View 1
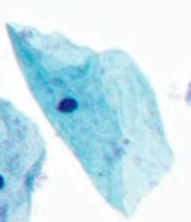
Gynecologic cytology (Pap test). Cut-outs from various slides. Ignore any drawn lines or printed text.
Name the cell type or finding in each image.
Seen here: superficial squamous cell(s) (category: normal cellular component).
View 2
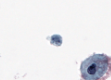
Trichomonas vaginalis. Category: organism.
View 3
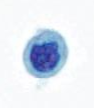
Seen here: HSIL (category: epithelial cell abnormality, squamous).